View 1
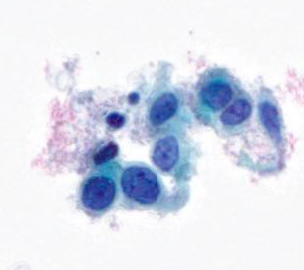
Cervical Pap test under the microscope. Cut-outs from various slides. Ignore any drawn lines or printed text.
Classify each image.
Interpretation: high-grade squamous intraepithelial lesion (HSIL).
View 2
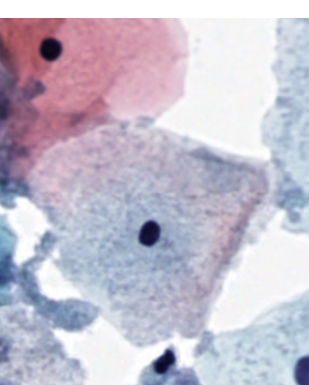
Shift in flora suggestive of bacterial vaginosis.
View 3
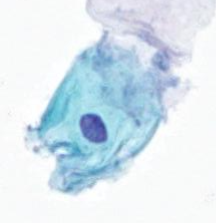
Interpretation: intermediate squamous cell(s).
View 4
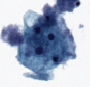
Read as shift in flora suggestive of bacterial vaginosis.
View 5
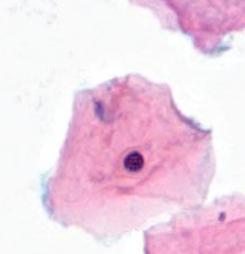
Read as superficial squamous cell(s).
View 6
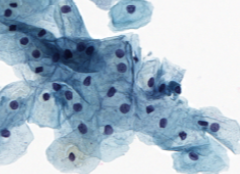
Intermediate squamous cell(s).